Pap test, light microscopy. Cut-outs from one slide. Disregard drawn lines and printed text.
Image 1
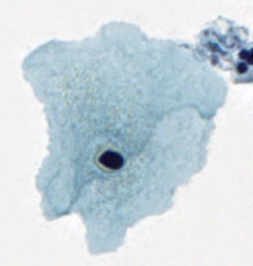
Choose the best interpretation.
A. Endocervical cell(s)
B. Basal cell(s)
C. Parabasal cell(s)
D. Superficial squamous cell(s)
D. Superficial squamous cell(s)
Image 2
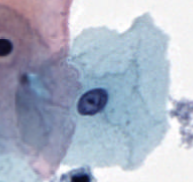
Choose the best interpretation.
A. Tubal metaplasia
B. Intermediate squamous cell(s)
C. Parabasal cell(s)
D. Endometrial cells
B. Intermediate squamous cell(s)
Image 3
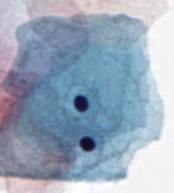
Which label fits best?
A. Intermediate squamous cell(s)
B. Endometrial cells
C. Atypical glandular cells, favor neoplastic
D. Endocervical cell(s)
A. Intermediate squamous cell(s)